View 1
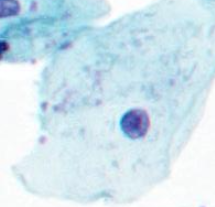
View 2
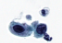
Cervical cytology, Papanicolaou stain.
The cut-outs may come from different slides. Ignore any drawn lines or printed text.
{"view_1": "Gardnerella vaginalis", "view_2": "HSIL"}